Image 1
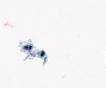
Cervical cytology, Papanicolaou stain.
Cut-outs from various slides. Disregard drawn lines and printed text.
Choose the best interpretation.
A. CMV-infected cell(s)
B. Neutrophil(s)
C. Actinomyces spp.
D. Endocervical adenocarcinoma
B. Neutrophil(s)
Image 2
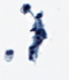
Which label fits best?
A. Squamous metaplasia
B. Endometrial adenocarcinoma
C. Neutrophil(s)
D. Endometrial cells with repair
C. Neutrophil(s)